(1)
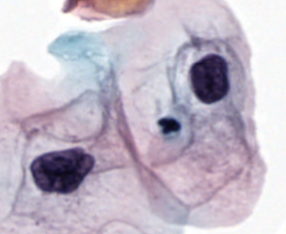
Papanicolaou-stained cervical cytology.
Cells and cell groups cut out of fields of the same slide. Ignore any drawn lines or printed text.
{"finding": "LSIL", "category": "epithelial cell abnormality, squamous"}
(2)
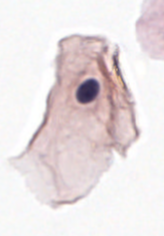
{"finding": "superficial squamous cell(s)", "category": "normal cellular component"}